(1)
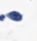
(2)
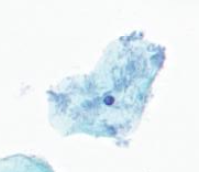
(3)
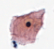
Gynecologic cytology (Pap test).
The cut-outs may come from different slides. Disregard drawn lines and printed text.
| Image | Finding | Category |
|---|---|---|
| 1 | squamous metaplasia | non-neoplastic finding |
| 2 | shift in flora suggestive of bacterial vaginosis | organism |
| 3 | superficial squamous cell(s) | normal cellular component |